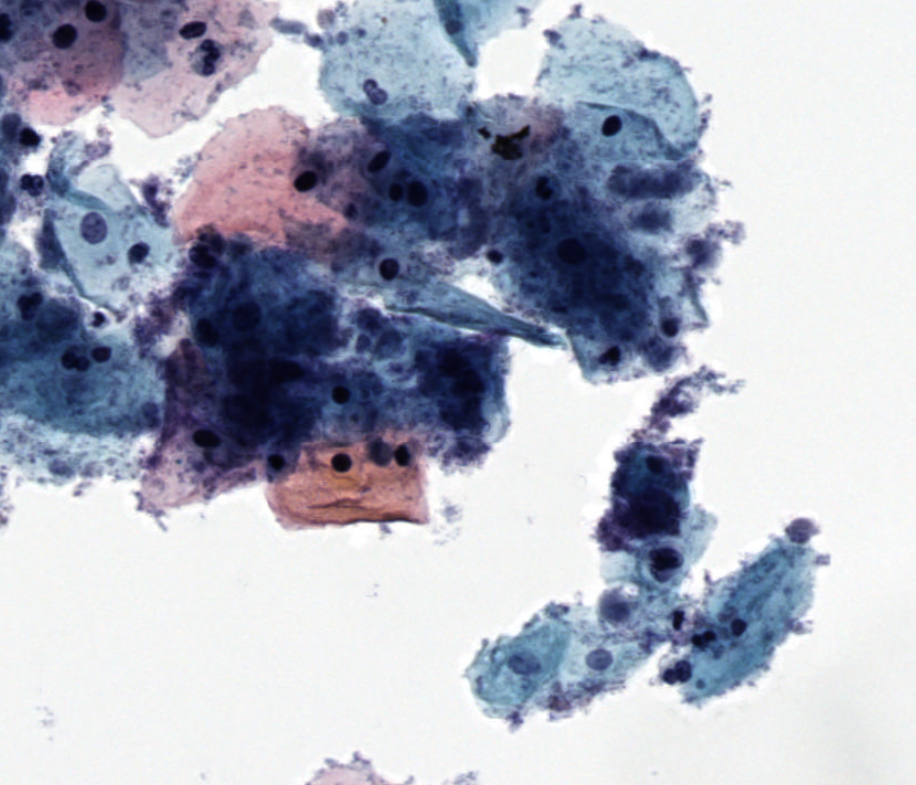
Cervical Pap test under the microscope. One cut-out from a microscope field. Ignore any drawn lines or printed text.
This shows Gardnerella vaginalis.